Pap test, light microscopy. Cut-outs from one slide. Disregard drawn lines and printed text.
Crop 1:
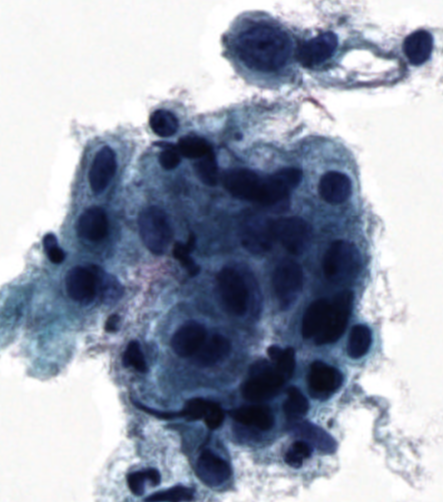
Finding: ASC-H
Category: epithelial cell abnormality, squamous
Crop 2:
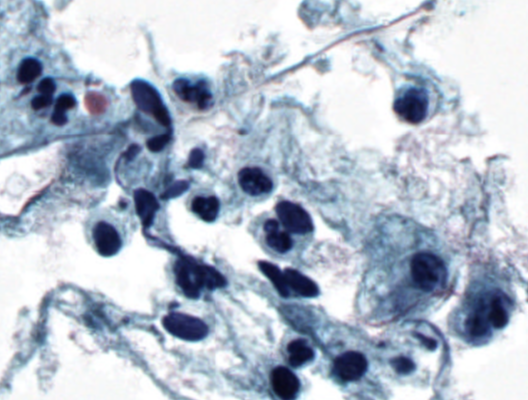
Finding: HSIL
Category: epithelial cell abnormality, squamous
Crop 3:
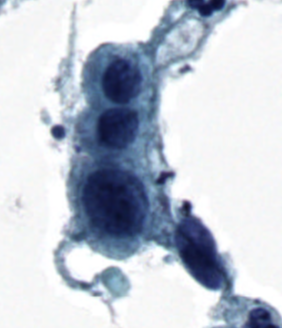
Finding: ASC-H
Category: epithelial cell abnormality, squamous
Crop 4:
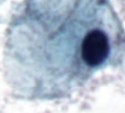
Finding: superficial squamous cell(s)
Category: normal cellular component